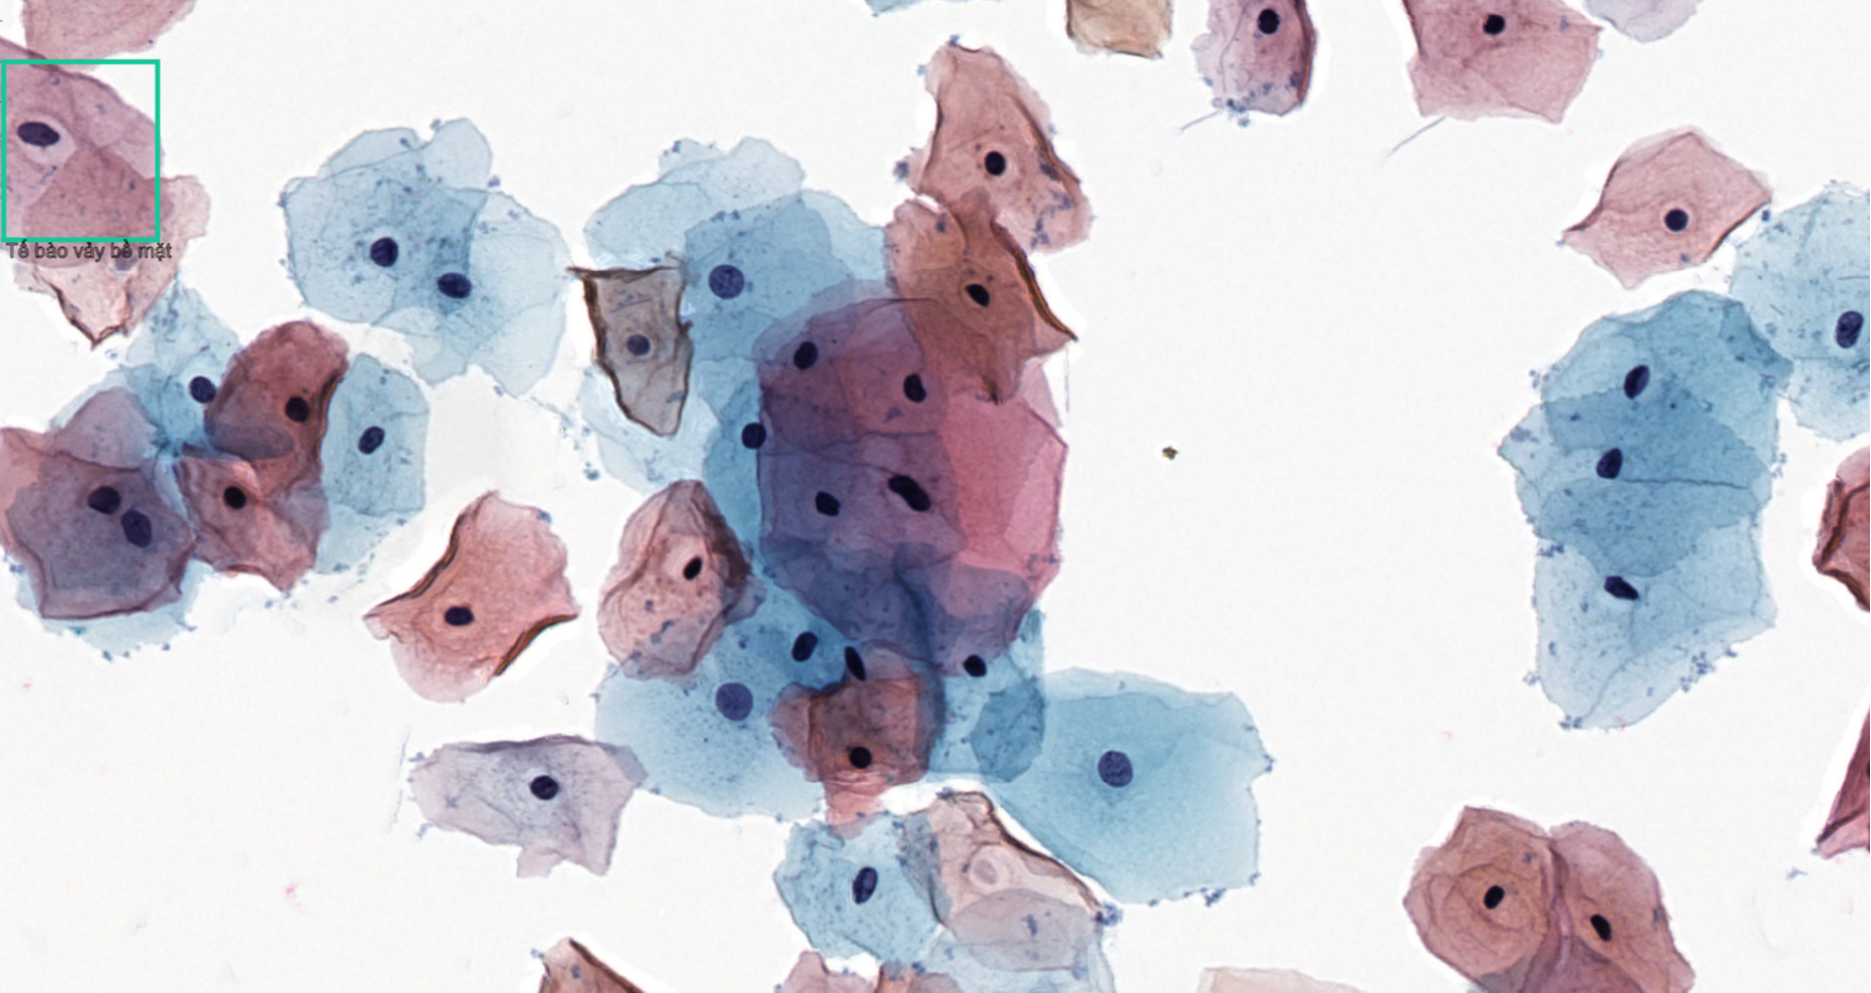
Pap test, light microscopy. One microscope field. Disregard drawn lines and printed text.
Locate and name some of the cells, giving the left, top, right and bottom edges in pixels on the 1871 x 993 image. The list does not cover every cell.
- left=235, top=73, right=514, bottom=335: intermediate squamous cell(s)
- left=345, top=465, right=587, bottom=713: superficial squamous cell(s)
- left=380, top=711, right=655, bottom=898: superficial squamous cell(s)
- left=873, top=7, right=1154, bottom=267: superficial squamous cell(s)
- left=961, top=641, right=1312, bottom=940: intermediate squamous cell(s)
- left=1392, top=783, right=1578, bottom=986: superficial squamous cell(s)
- left=1501, top=440, right=1783, bottom=755: intermediate squamous cell(s)
- left=1532, top=93, right=1809, bottom=309: superficial squamous cell(s)